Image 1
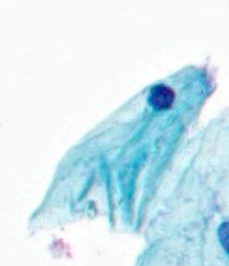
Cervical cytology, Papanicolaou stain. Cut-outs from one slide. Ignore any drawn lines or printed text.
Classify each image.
Seen here: superficial squamous cell(s) (category: normal cellular component).
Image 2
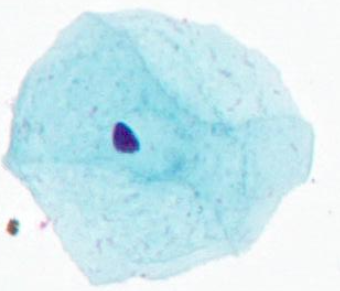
The finding here is superficial squamous cell(s).
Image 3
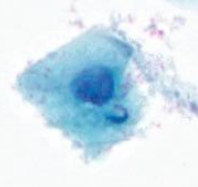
Squamous metaplasia. Category: non-neoplastic finding.
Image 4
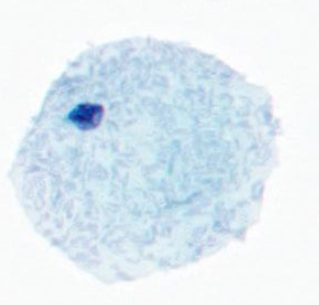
The finding here is superficial squamous cell(s).